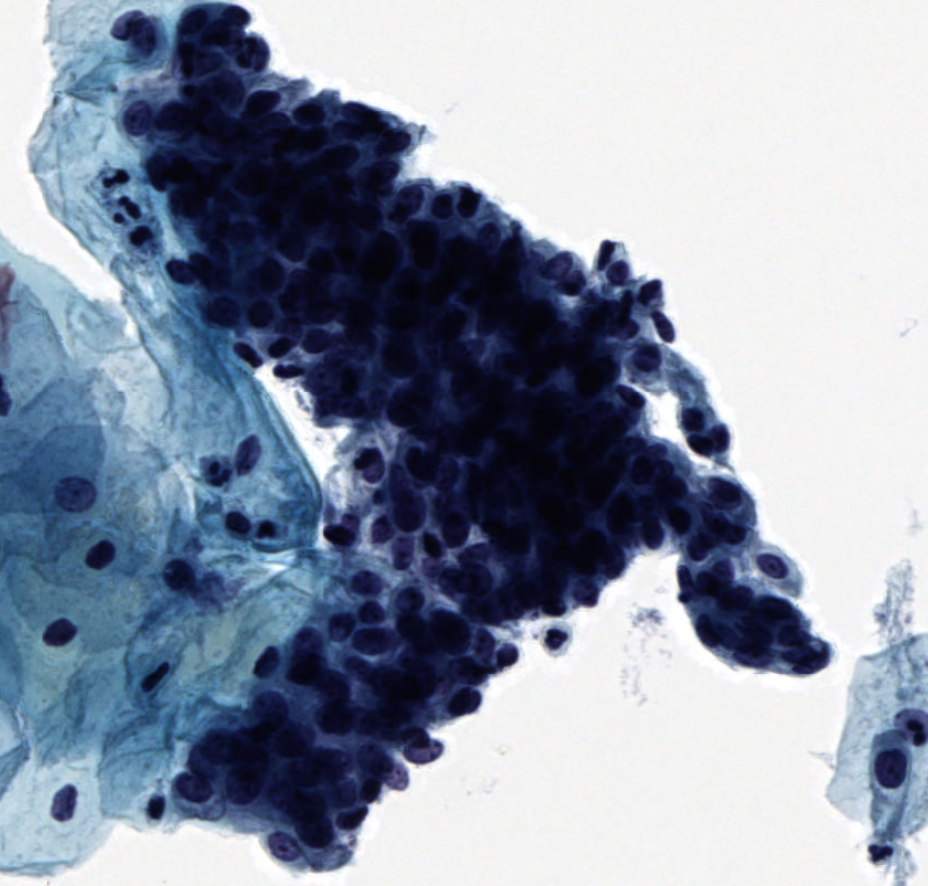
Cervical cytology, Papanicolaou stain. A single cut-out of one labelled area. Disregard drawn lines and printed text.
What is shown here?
Endocervical cell(s). Category: normal cellular component.